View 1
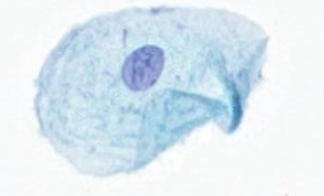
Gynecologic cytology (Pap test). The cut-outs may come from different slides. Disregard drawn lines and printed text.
{"finding": "intermediate squamous cell(s)", "category": "normal cellular component"}
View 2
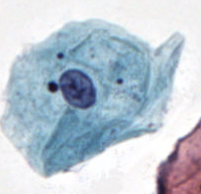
{"finding": "intermediate squamous cell(s)", "category": "normal cellular component"}
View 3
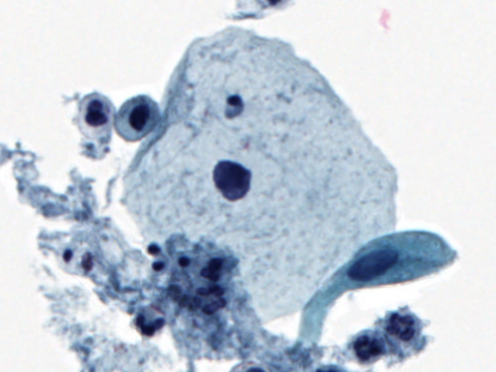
{"finding": "intermediate squamous cell(s)", "category": "normal cellular component"}